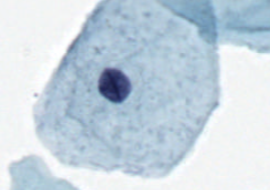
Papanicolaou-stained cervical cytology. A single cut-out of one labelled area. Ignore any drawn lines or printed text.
Intermediate squamous cell(s).